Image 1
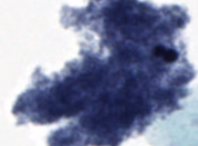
Papanicolaou-stained cervical cytology.
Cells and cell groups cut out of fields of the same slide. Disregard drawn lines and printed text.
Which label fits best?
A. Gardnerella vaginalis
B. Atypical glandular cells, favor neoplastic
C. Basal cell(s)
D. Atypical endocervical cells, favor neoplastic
A. Gardnerella vaginalis
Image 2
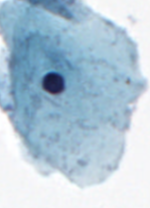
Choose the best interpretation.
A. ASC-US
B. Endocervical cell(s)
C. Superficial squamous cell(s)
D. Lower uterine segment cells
C. Superficial squamous cell(s)
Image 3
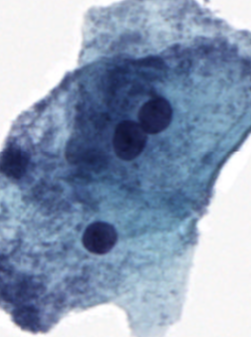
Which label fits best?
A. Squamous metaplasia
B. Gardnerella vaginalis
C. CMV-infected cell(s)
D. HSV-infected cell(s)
B. Gardnerella vaginalis